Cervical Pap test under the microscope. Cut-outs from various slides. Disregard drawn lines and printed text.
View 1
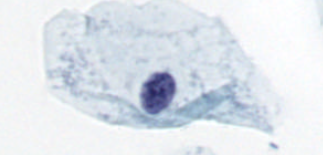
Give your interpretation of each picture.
Intermediate squamous cell(s). Category: normal cellular component.
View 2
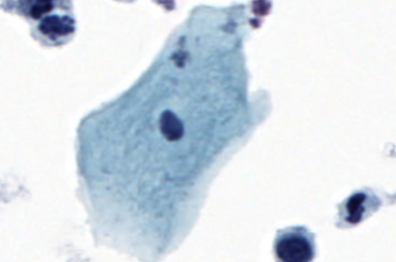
Interpretation: superficial squamous cell(s).
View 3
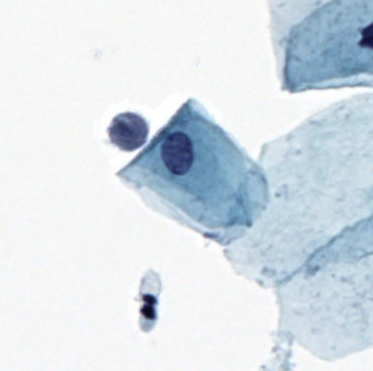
Seen here: intermediate squamous cell(s) (category: normal cellular component).
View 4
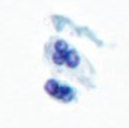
This shows polymorphonuclear neutrophil(s).
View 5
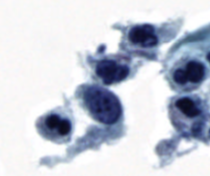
Interpretation: HSIL.
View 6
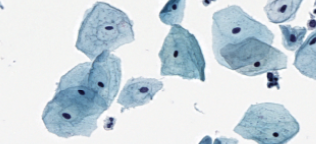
Intermediate squamous cell(s). Category: normal cellular component.